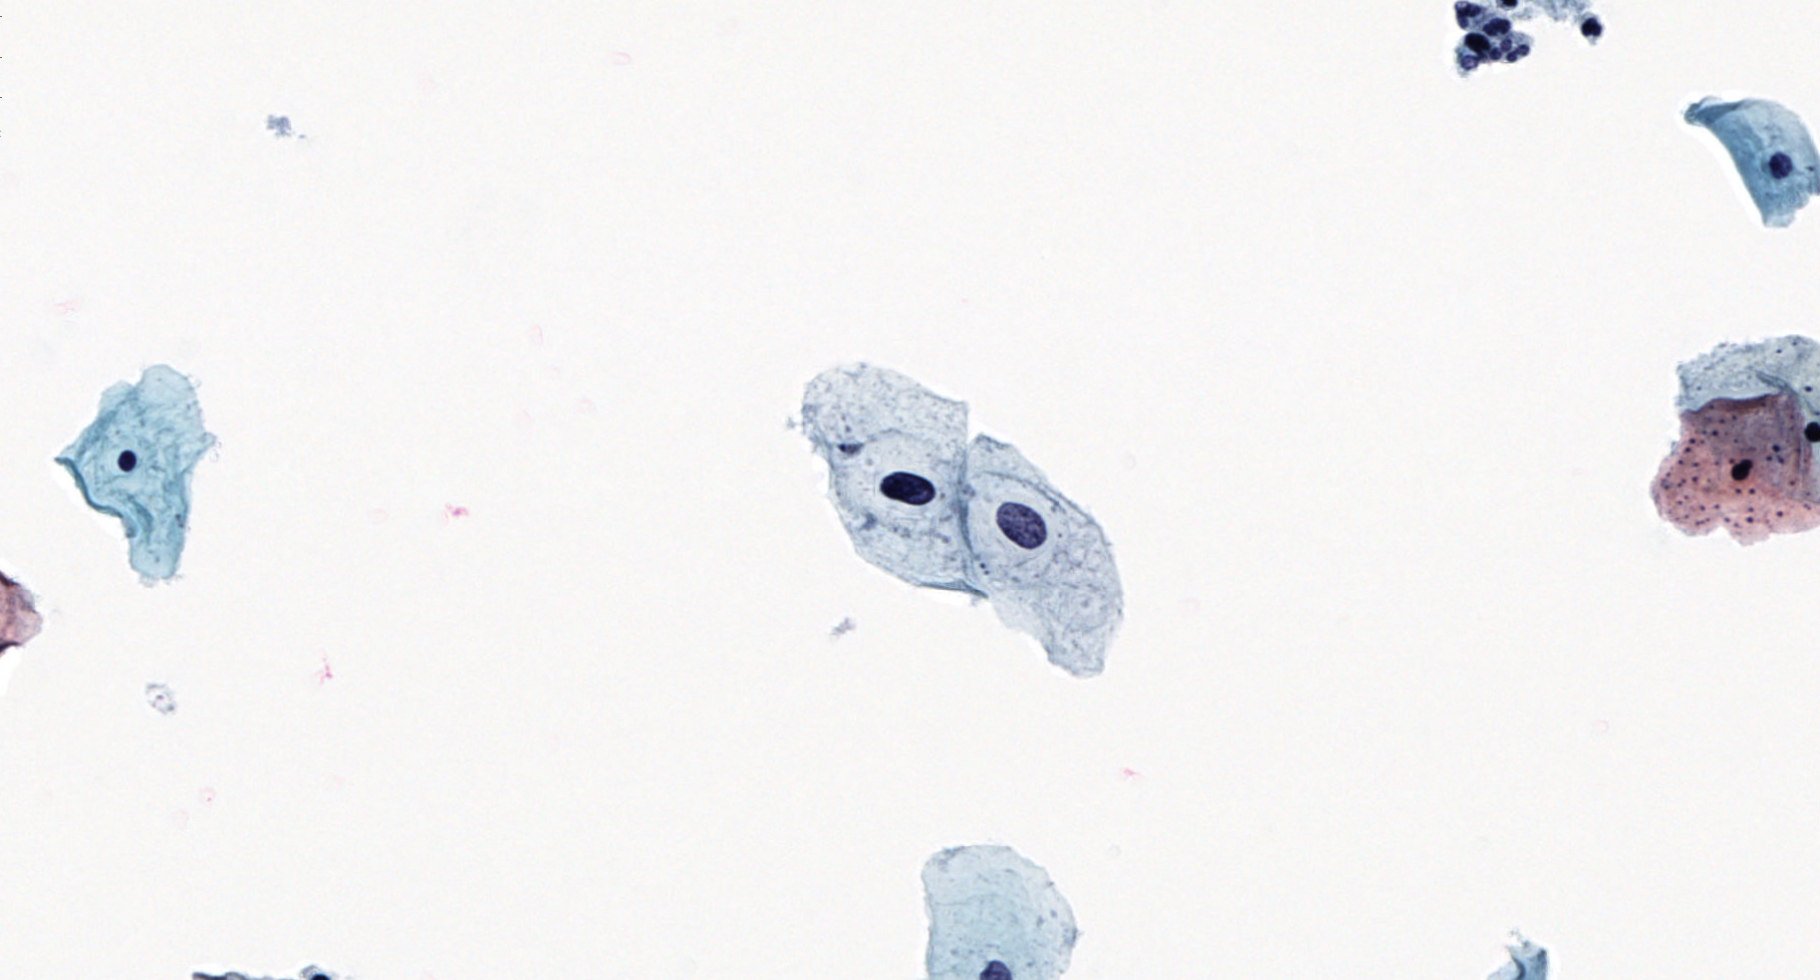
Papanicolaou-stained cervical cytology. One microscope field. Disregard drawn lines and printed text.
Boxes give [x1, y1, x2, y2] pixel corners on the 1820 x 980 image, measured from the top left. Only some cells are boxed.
1. Superficial squamous cell(s): [37, 344, 326, 649]
2. Intermediate squamous cell(s): [741, 349, 1215, 710]
3. Superficial squamous cell(s): [1643, 363, 1820, 570]